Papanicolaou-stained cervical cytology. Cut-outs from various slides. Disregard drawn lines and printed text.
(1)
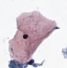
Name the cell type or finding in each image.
This shows superficial squamous cell(s).
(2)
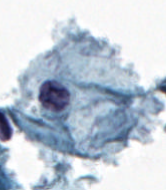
Intermediate squamous cell(s). Category: normal cellular component.
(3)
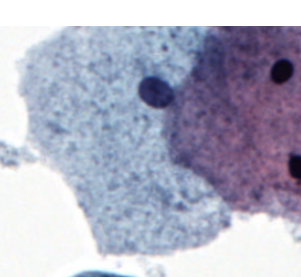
This shows intermediate squamous cell(s).
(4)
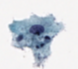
This shows intermediate squamous cell(s).
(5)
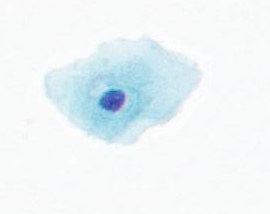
The finding here is intermediate squamous cell(s).
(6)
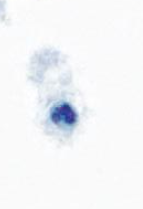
Interpretation: polymorphonuclear neutrophil(s).